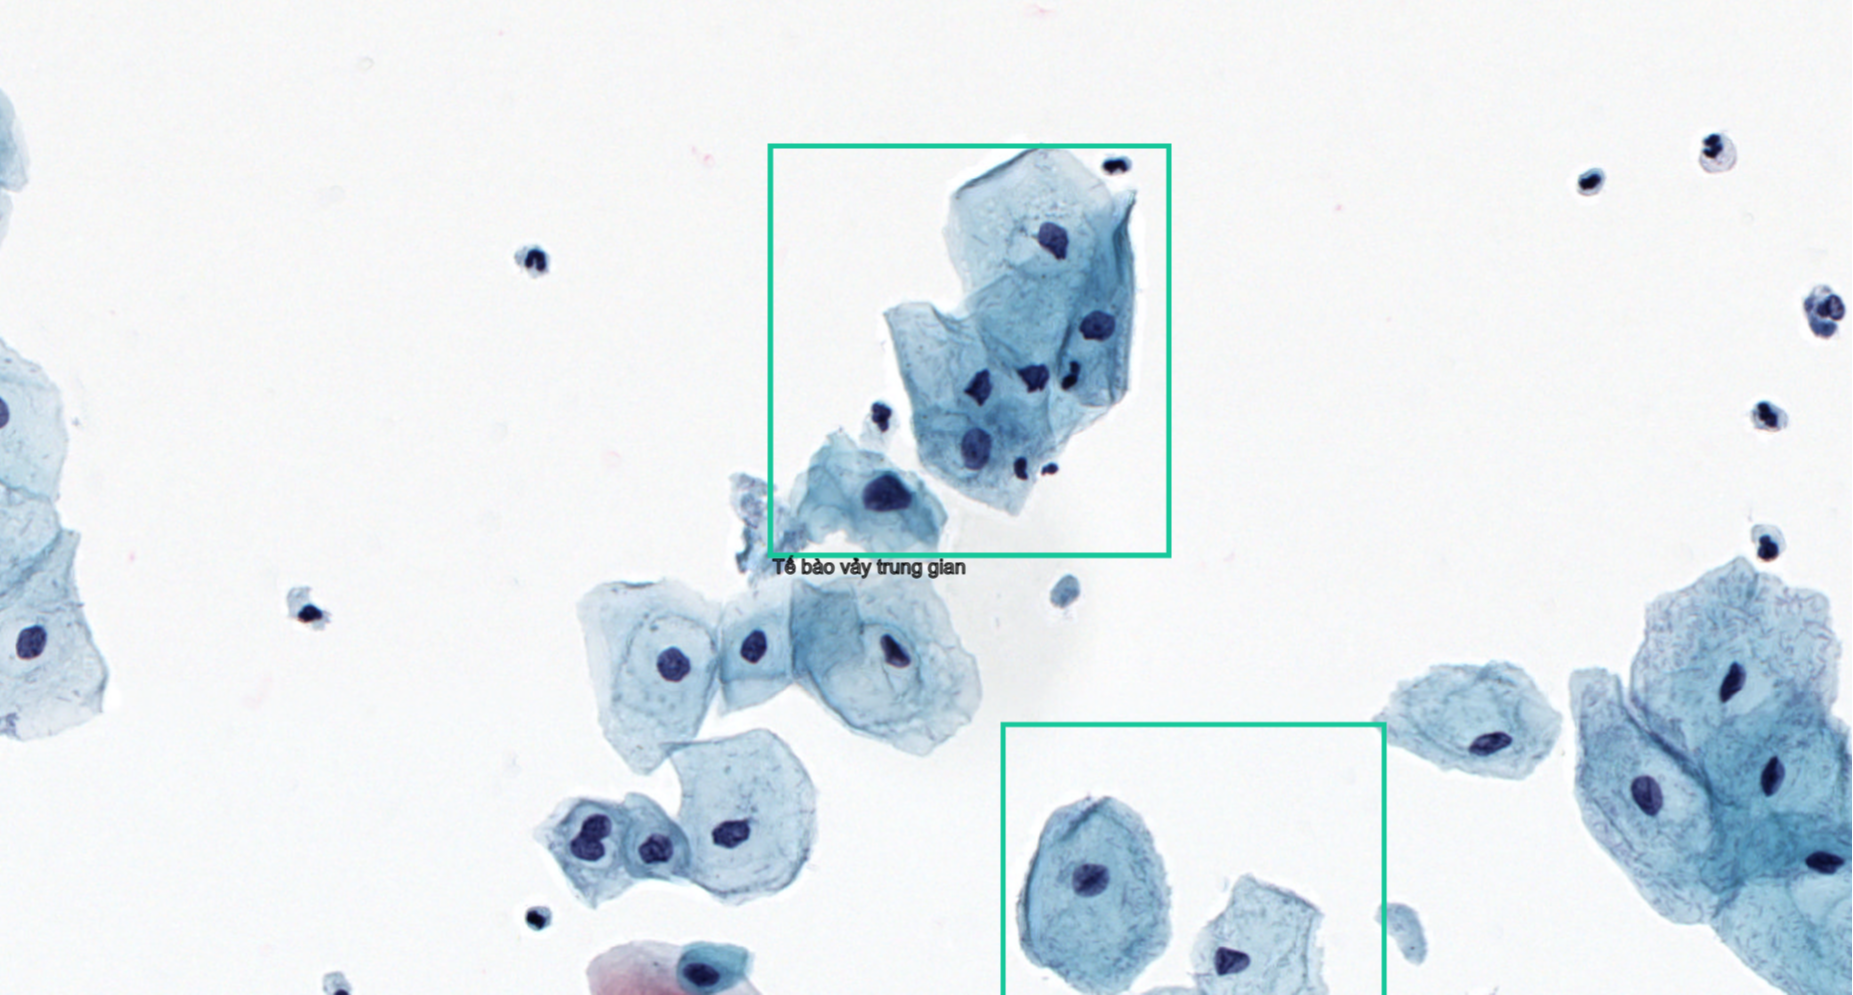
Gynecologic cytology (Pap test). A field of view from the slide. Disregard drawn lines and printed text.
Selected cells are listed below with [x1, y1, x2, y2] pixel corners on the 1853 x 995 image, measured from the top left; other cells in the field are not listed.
- [457, 205, 586, 329]: neutrophil(s)
- [577, 540, 986, 886]: intermediate squamous cell(s)
- [771, 146, 1169, 556]: intermediate squamous cell(s)
- [1004, 725, 1385, 995]: intermediate squamous cell(s)
- [1650, 102, 1794, 235]: neutrophil(s)
- [1713, 366, 1822, 466]: neutrophil(s)